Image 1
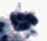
Pap test, light microscopy.
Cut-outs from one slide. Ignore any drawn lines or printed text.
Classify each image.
This shows atypical endometrial cells, NOS.
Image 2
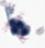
Interpretation: endocervical cells with repair.
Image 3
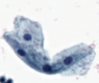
This shows squamous cell(s) with repair.
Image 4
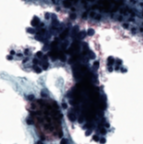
Read as atypical endometrial cells, NOS.
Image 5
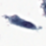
This shows endocervical cells with repair.
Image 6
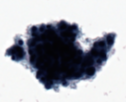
Seen here: atypical endometrial cells, NOS (category: epithelial cell abnormality, glandular).